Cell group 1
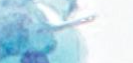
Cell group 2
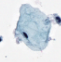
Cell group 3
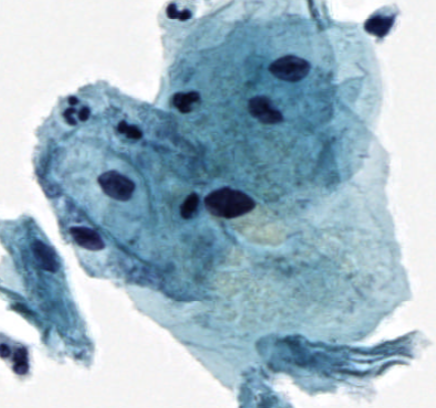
Pap test, light microscopy.
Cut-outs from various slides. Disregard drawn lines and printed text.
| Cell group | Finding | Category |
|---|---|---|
| 1 | Candida spp. | organism |
| 2 | intermediate squamous cell(s) | normal cellular component |
| 3 | intermediate squamous cell(s) | normal cellular component |